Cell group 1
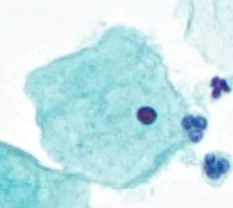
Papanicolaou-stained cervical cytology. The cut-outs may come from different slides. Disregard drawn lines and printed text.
This shows superficial squamous cell(s).
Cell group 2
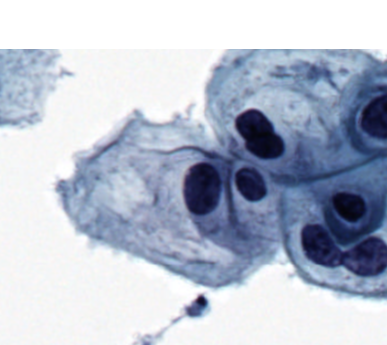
Low-grade squamous intraepithelial lesion (LSIL).
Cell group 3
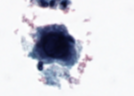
The finding here is cell(s) infected with herpes simplex virus (HSV).